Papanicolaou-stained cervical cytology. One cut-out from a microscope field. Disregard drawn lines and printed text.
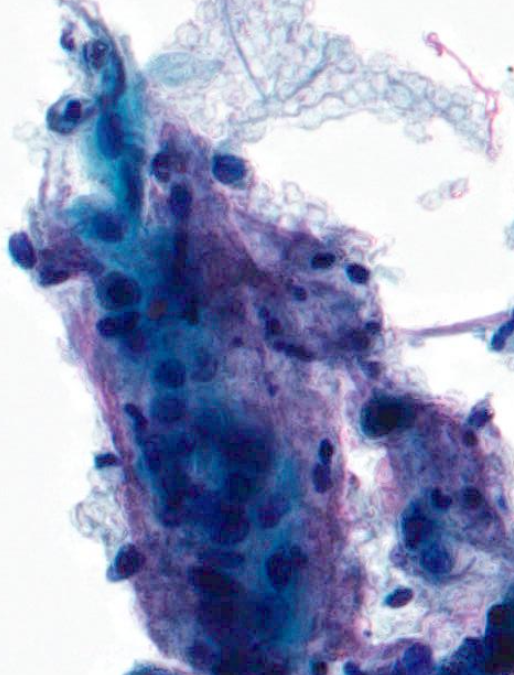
Finding: squamous metaplasia
Category: non-neoplastic finding